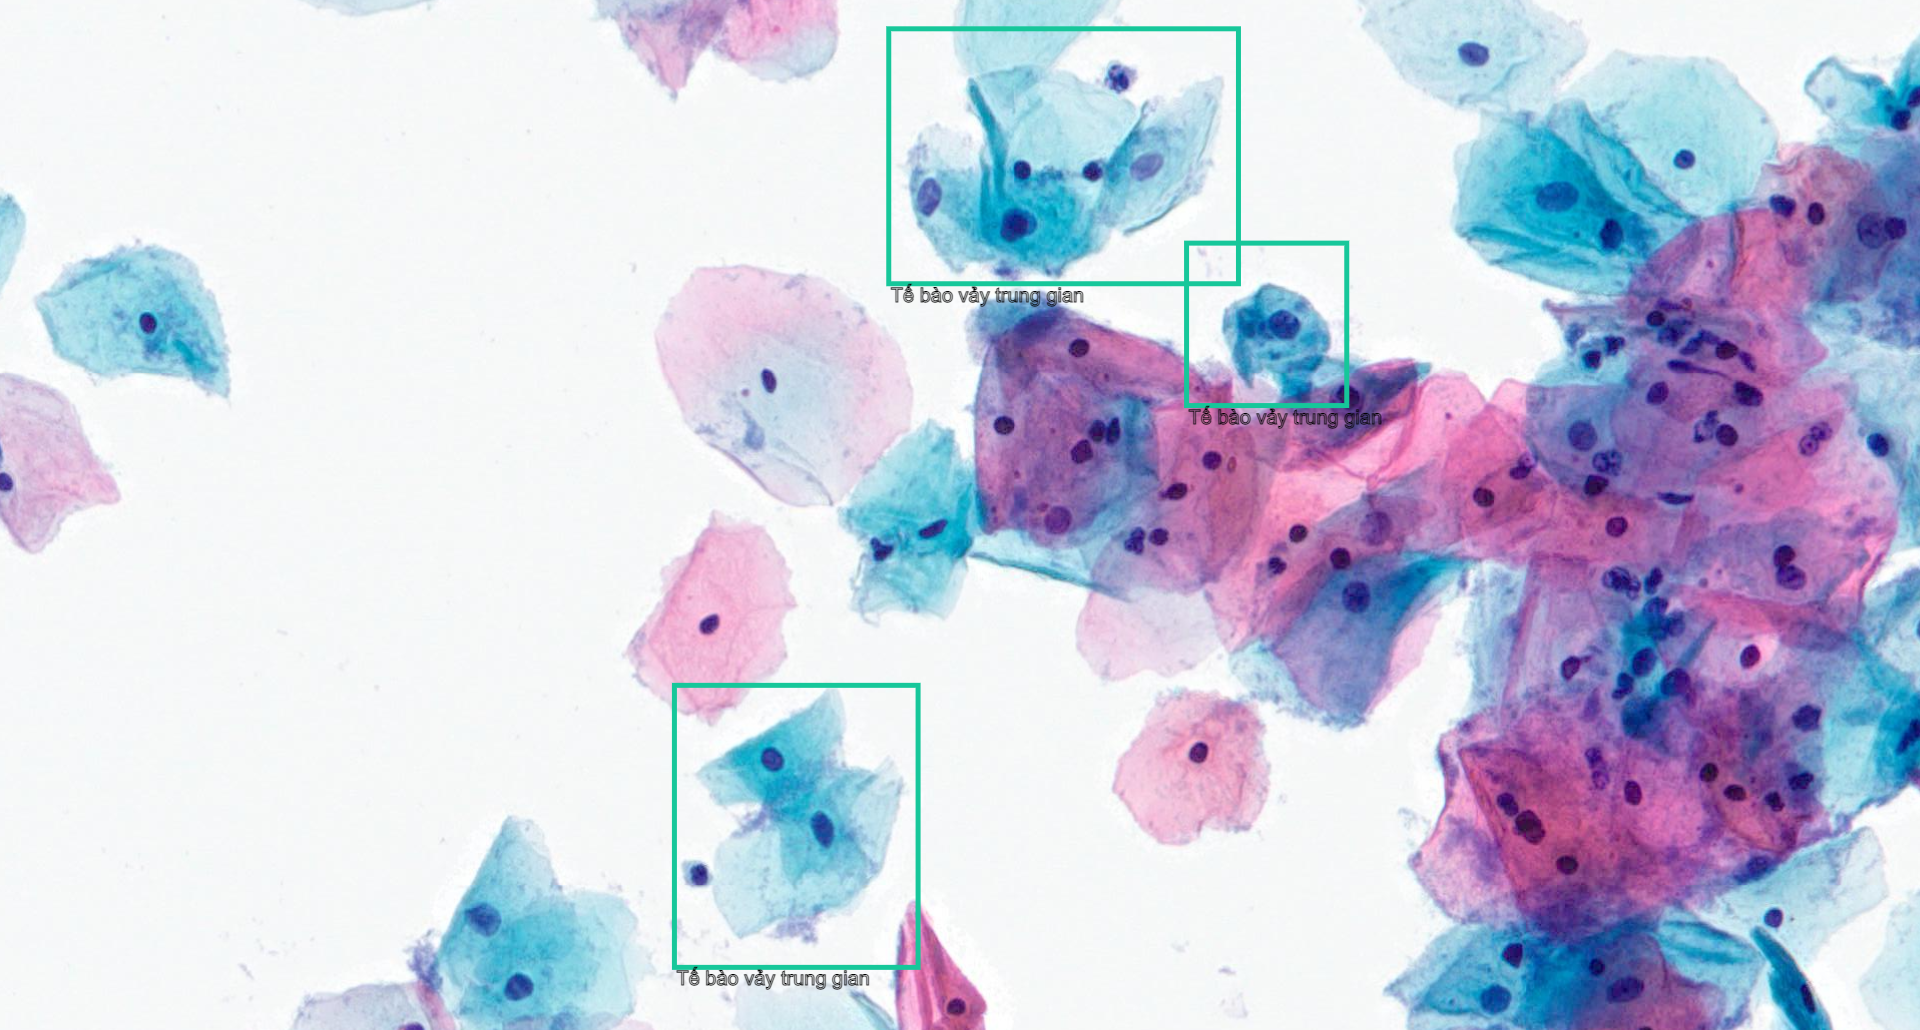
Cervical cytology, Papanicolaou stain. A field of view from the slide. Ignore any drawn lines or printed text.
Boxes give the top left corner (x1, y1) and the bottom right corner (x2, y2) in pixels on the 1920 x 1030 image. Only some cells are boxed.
1. Superficial squamous cell(s): x1=25, y1=221, x2=266, y2=428
2. Intermediate squamous cell(s): x1=674, y1=685, x2=918, y2=967
3. Intermediate squamous cell(s): x1=889, y1=29, x2=1238, y2=284
4. Superficial squamous cell(s): x1=1087, y1=674, x2=1293, y2=857
5. Intermediate squamous cell(s): x1=1187, y1=243, x2=1347, y2=406